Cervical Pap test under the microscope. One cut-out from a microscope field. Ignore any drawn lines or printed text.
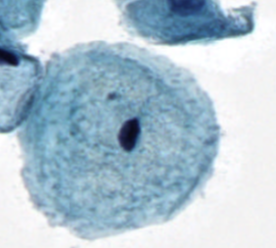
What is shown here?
Superficial squamous cell(s).